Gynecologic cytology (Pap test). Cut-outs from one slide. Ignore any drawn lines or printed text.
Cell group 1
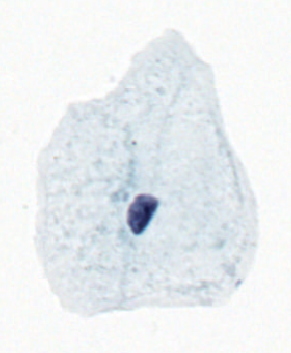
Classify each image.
Intermediate squamous cell(s).
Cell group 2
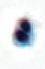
This shows parabasal cell(s).
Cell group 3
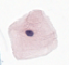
The finding here is superficial squamous cell(s).
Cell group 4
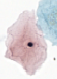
Superficial squamous cell(s).
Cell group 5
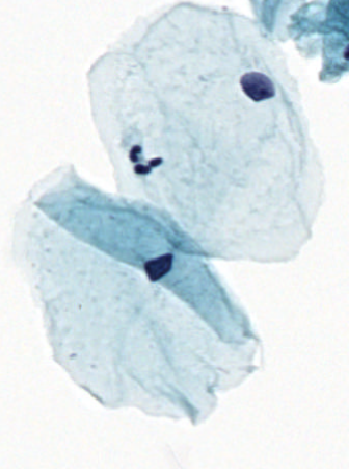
Intermediate squamous cell(s). Category: normal cellular component.
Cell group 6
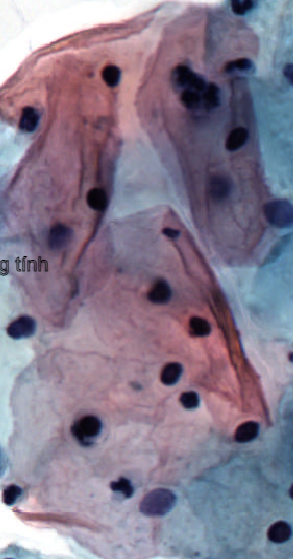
Seen here: superficial squamous cell(s) (category: normal cellular component).
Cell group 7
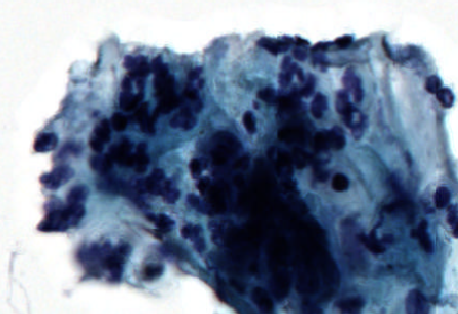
This shows neutrophil(s).
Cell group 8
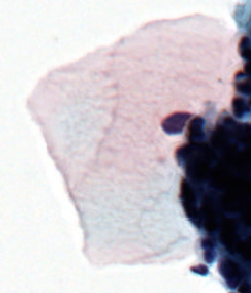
Interpretation: superficial squamous cell(s).